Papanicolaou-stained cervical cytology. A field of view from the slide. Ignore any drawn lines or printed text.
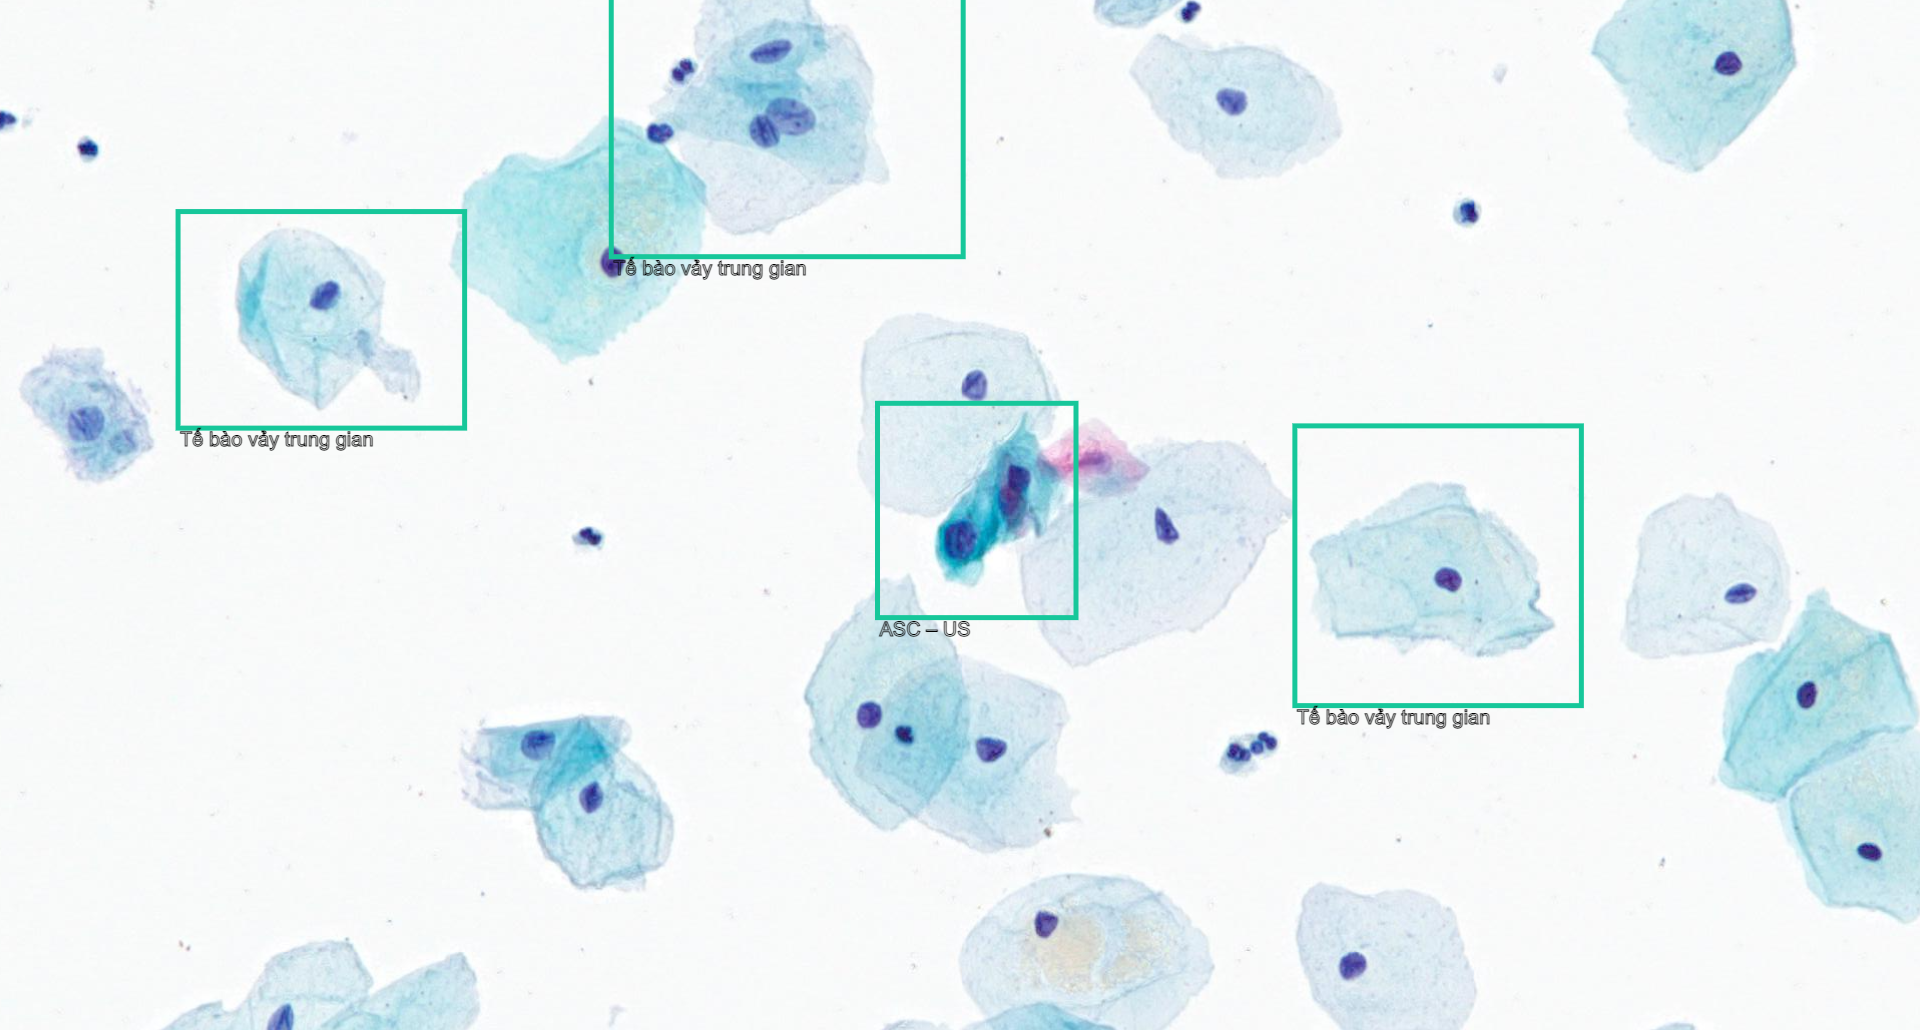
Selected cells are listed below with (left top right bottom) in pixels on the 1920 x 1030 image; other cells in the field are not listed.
- (178 212 465 428): intermediate squamous cell(s)
- (431 672 715 920): intermediate squamous cell(s)
- (611 0 963 257): intermediate squamous cell(s)
- (877 403 1076 618): atypical squamous cells of undetermined significance (ASC-US)
- (1090 6 1385 225): intermediate squamous cell(s)
- (1187 706 1299 823): polymorphonuclear neutrophil(s)
- (1295 426 1581 706): intermediate squamous cell(s)